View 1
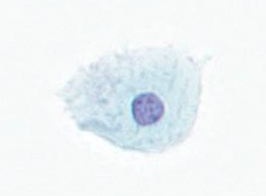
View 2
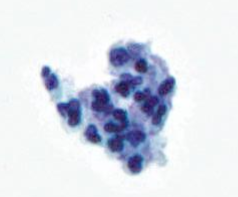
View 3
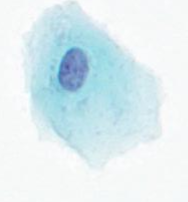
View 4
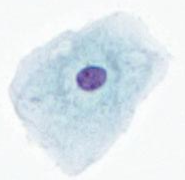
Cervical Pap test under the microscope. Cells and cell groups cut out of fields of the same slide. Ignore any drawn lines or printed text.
View 1: intermediate squamous cell(s)
View 2: polymorphonuclear neutrophil(s)
View 3: intermediate squamous cell(s)
View 4: intermediate squamous cell(s)